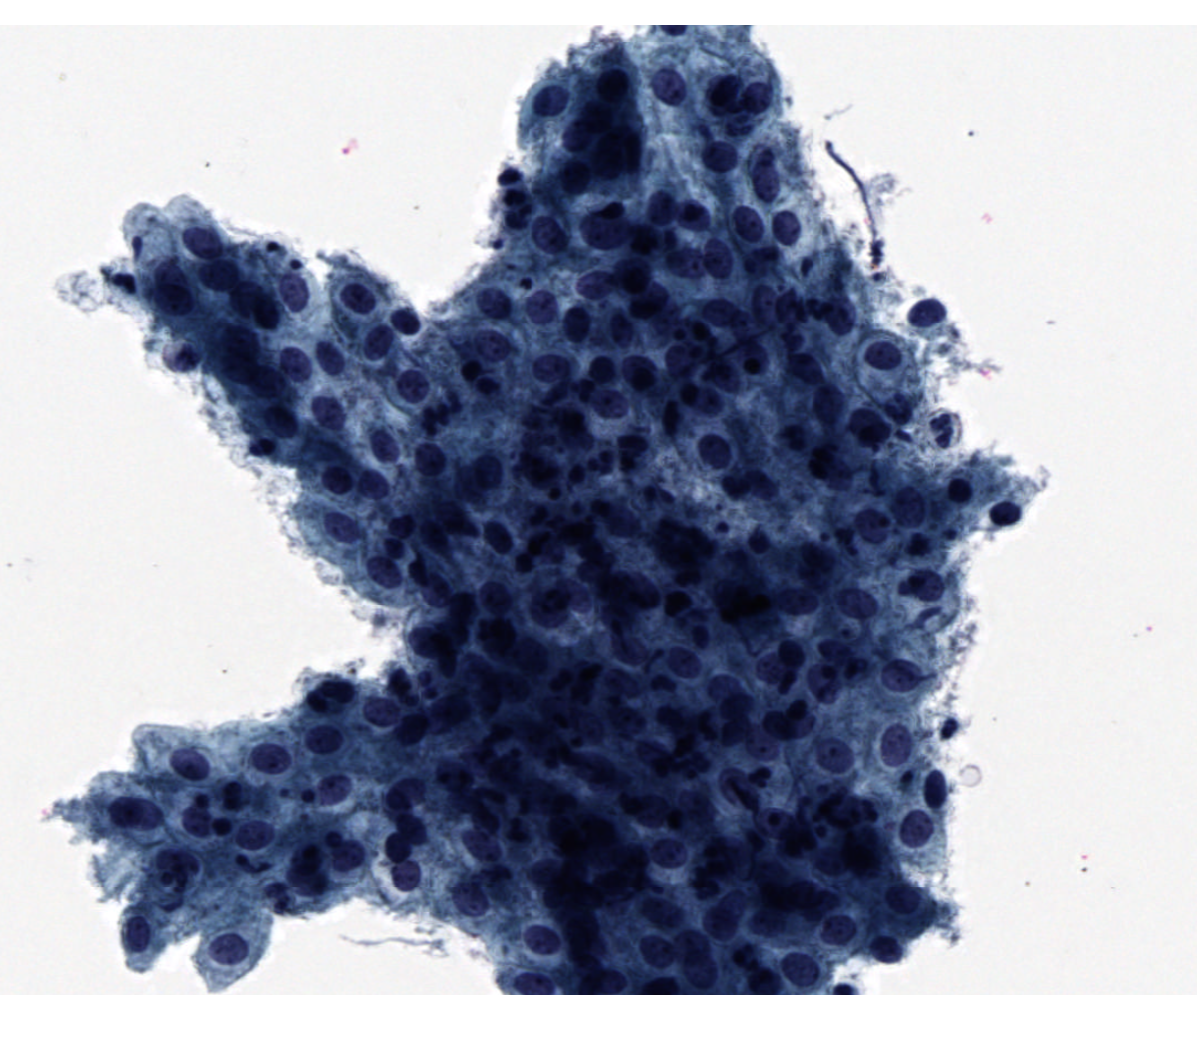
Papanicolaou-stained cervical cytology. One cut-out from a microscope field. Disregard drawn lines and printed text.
Interpretation: parabasal cell(s).